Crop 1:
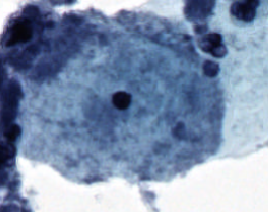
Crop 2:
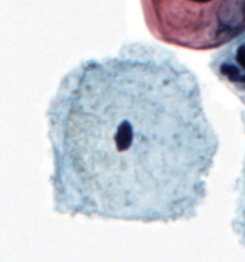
Papanicolaou-stained cervical cytology.
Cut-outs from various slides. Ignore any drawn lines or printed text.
Crop 1: Gardnerella vaginalis
Crop 2: superficial squamous cell(s)